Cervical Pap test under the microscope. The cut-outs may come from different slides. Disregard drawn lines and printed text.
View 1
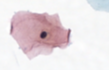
Finding: superficial squamous cell(s)
Category: normal cellular component
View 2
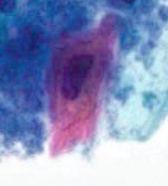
Finding: keratotic change
Category: non-neoplastic finding
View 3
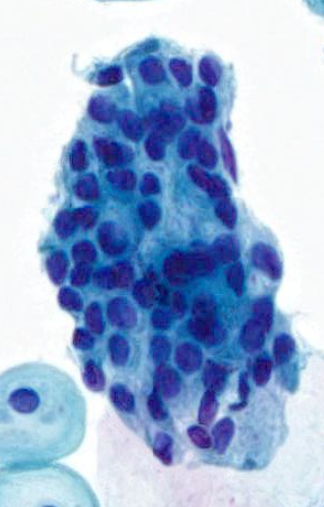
Finding: squamous metaplasia
Category: non-neoplastic finding
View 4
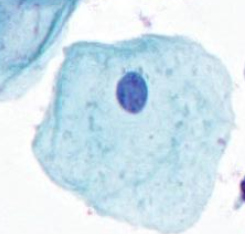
Finding: intermediate squamous cell(s)
Category: normal cellular component
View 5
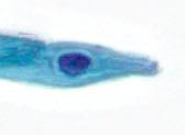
Finding: squamous metaplasia
Category: non-neoplastic finding
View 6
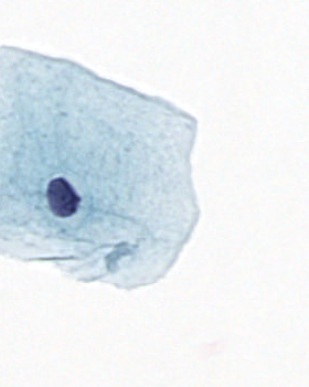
Finding: intermediate squamous cell(s)
Category: normal cellular component